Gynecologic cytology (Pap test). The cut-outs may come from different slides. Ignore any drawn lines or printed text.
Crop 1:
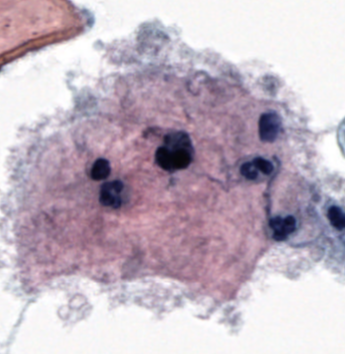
Seen here: superficial squamous cell(s) (category: normal cellular component).
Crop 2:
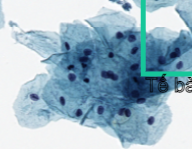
Intermediate squamous cell(s). Category: normal cellular component.
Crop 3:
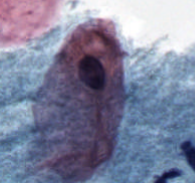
This shows intermediate squamous cell(s).
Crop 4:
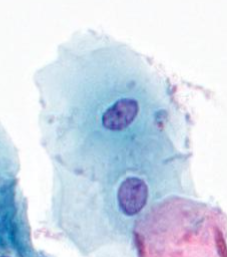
This shows atypical squamous cells of undetermined significance (ASC-US).
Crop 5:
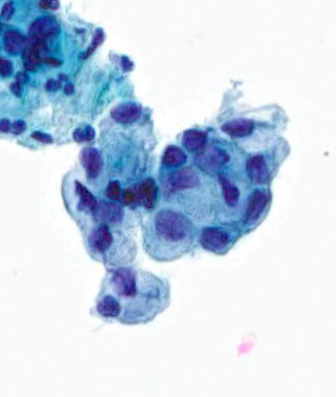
Atypical squamous cells, cannot exclude HSIL (ASC-H).